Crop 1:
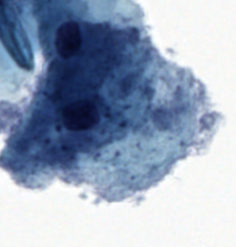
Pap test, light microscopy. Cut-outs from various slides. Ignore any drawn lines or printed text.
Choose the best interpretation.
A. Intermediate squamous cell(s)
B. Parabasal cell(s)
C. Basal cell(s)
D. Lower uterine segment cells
A. Intermediate squamous cell(s)
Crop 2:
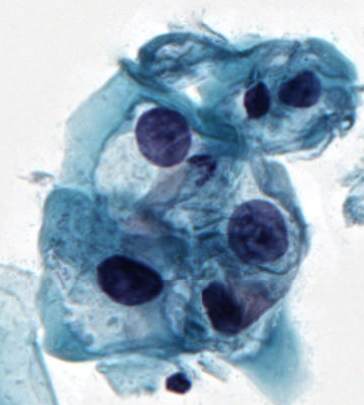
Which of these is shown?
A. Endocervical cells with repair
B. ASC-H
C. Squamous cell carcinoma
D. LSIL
D. LSIL
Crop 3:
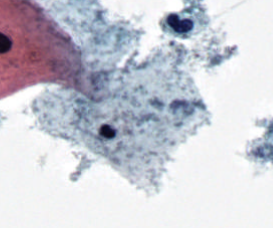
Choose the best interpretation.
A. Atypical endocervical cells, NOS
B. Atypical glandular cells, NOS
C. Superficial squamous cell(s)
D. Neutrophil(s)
C. Superficial squamous cell(s)